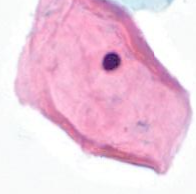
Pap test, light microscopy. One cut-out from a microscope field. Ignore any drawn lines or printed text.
Finding: superficial squamous cell(s)
Category: normal cellular component